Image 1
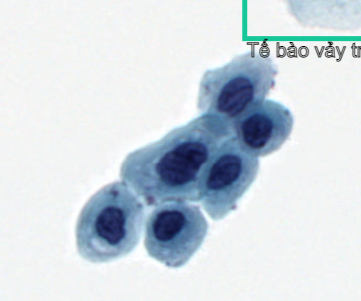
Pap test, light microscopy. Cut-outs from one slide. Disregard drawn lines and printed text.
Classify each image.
Interpretation: atypical squamous cells, cannot exclude HSIL (ASC-H).
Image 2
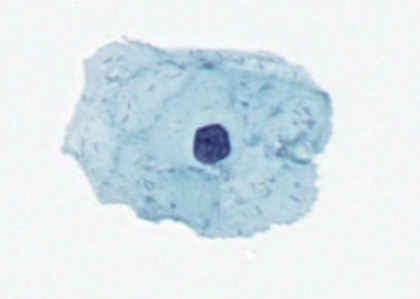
Intermediate squamous cell(s). Category: normal cellular component.
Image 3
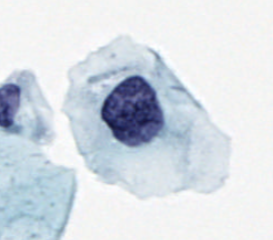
Seen here: LSIL (category: epithelial cell abnormality, squamous).
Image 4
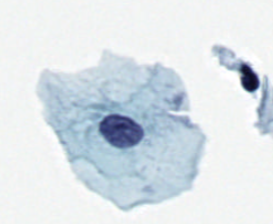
Intermediate squamous cell(s).
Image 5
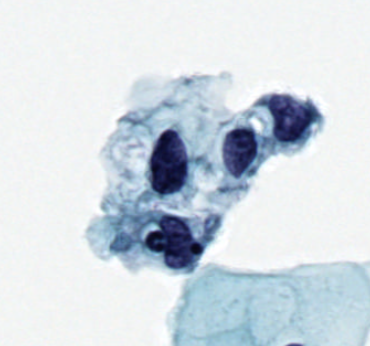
Seen here: LSIL (category: epithelial cell abnormality, squamous).